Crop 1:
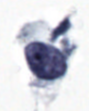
Gynecologic cytology (Pap test).
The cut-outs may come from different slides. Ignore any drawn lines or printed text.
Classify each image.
Interpretation: high-grade squamous intraepithelial lesion (HSIL).
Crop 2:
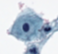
This shows intermediate squamous cell(s).
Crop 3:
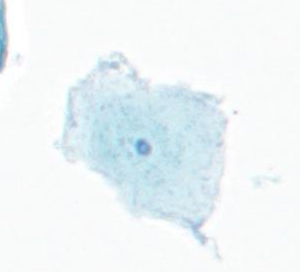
Read as superficial squamous cell(s).
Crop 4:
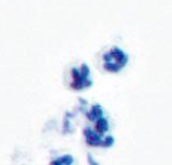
Interpretation: polymorphonuclear neutrophil(s).
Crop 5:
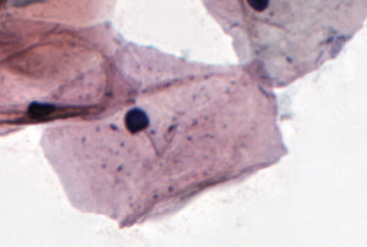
Superficial squamous cell(s).
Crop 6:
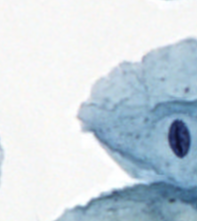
Read as intermediate squamous cell(s).
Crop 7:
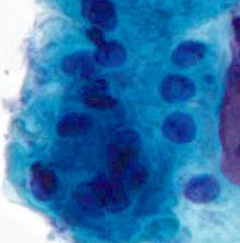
Seen here: intermediate squamous cell(s) (category: normal cellular component).
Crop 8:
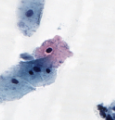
Interpretation: squamous cell(s) with a perinuclear halo.